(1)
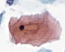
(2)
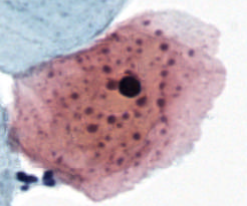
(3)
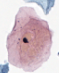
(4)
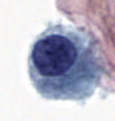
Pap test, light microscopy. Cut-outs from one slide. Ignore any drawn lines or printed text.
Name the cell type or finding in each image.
Image 1: superficial squamous cell(s)
Image 2: superficial squamous cell(s)
Image 3: superficial squamous cell(s)
Image 4: atypical squamous cells, cannot exclude HSIL (ASC-H)